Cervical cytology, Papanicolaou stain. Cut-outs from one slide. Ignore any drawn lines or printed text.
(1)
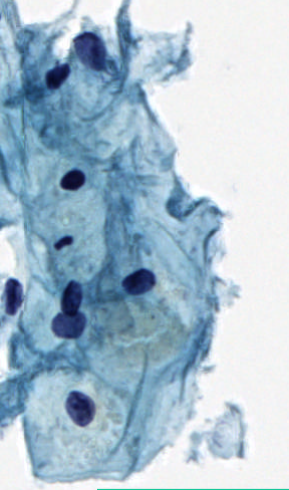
This shows intermediate squamous cell(s).
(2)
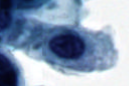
Read as squamous metaplasia.
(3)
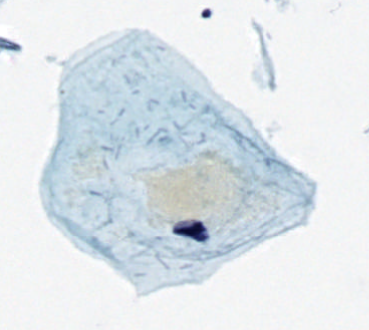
Seen here: superficial squamous cell(s) (category: normal cellular component).
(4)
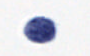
This shows lymphocyte(s).